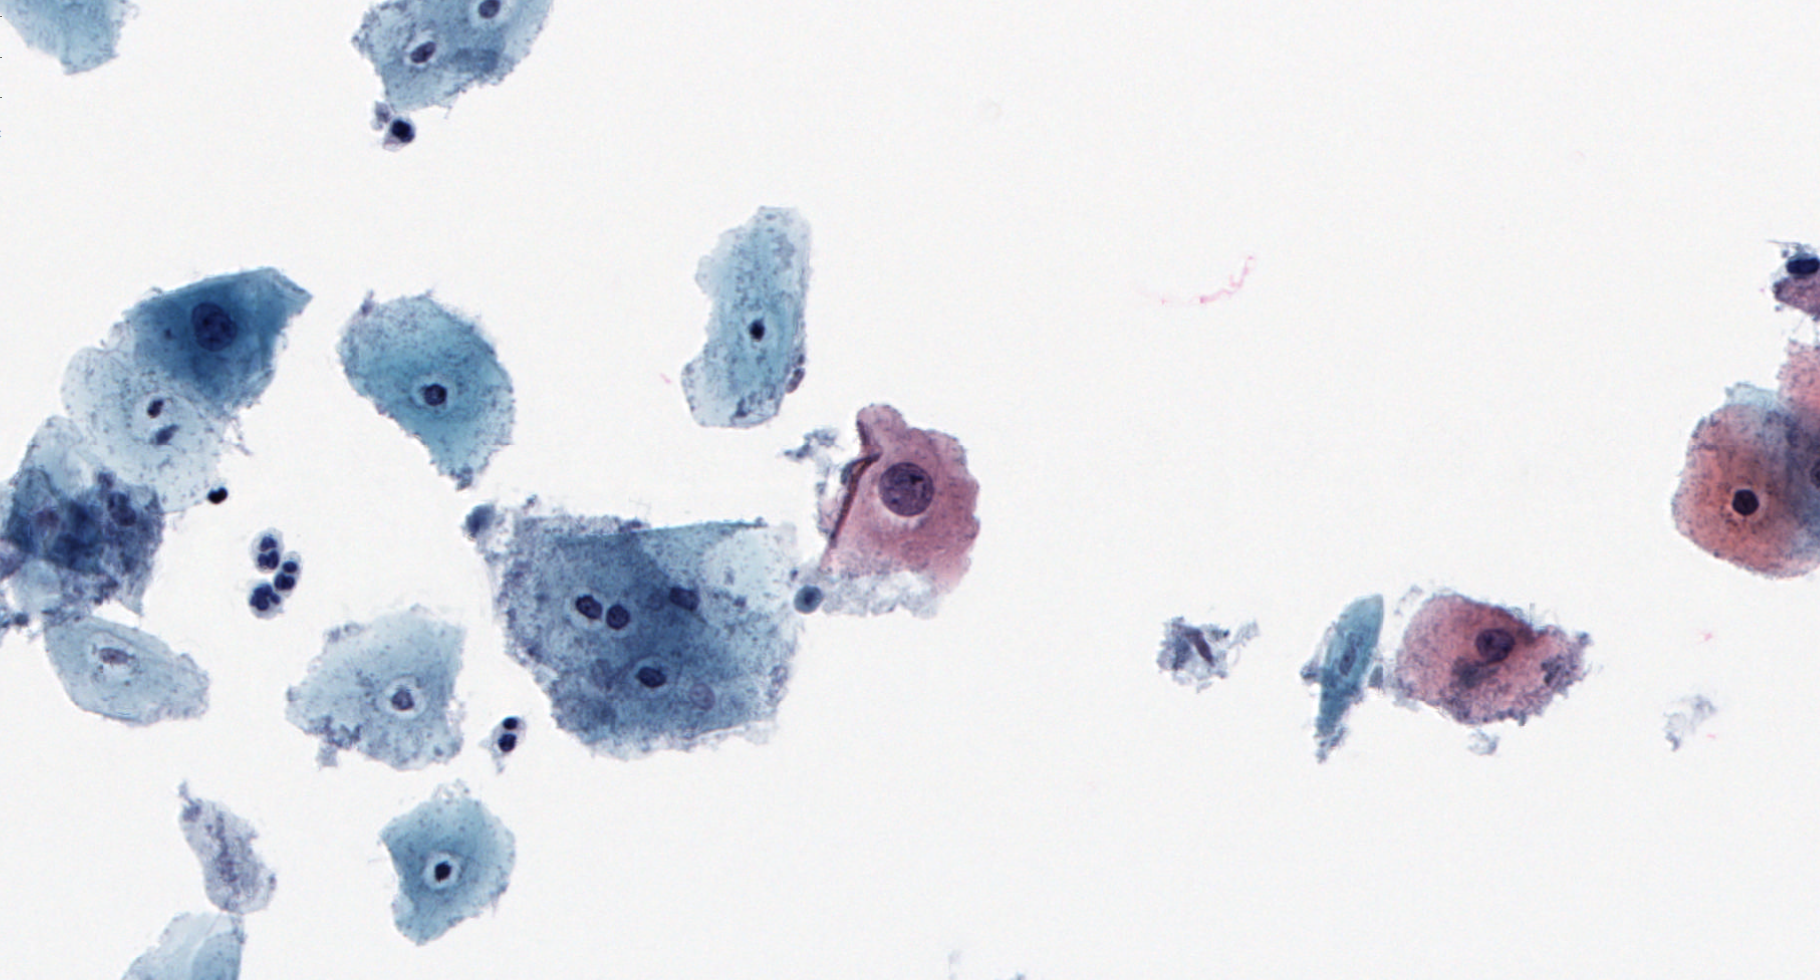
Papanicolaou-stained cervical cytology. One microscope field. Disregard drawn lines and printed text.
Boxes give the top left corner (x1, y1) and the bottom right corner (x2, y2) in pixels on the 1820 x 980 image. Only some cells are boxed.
1. Squamous cell(s) with a perinuclear halo: x1=311, y1=767, x2=584, y2=963
2. Trichomonas vaginalis: x1=371, y1=438, x2=581, y2=610
3. Trichomonas vaginalis: x1=706, y1=519, x2=910, y2=681